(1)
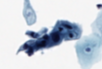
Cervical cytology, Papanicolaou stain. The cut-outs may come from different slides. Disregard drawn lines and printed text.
{"finding": "ASC-US", "category": "epithelial cell abnormality, squamous"}
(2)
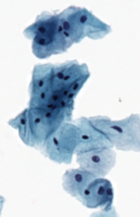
{"finding": "intermediate squamous cell(s)", "category": "normal cellular component"}
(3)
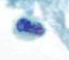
{"finding": "neutrophil(s)"}
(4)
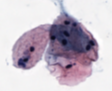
{"finding": "superficial squamous cell(s)", "category": "normal cellular component"}
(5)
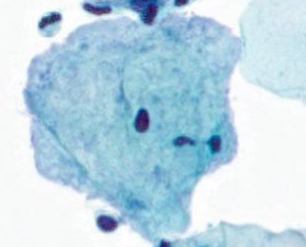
{"finding": "superficial squamous cell(s)", "category": "normal cellular component"}